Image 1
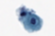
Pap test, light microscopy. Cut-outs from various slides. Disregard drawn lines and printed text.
Squamous metaplasia. Category: non-neoplastic finding.
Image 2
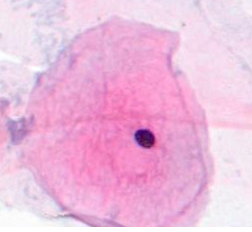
This shows superficial squamous cell(s).
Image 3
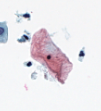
Superficial squamous cell(s).
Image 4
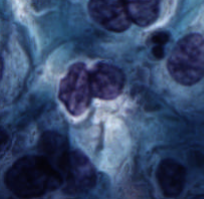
Seen here: LSIL (category: epithelial cell abnormality, squamous).
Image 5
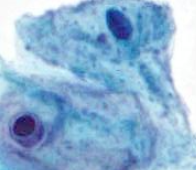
Read as shift in flora suggestive of bacterial vaginosis.